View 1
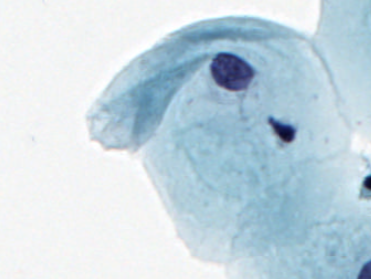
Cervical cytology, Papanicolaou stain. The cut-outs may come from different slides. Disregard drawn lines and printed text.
Finding: intermediate squamous cell(s)
Category: normal cellular component
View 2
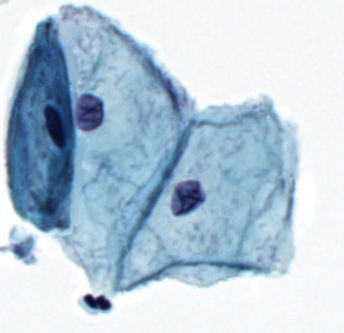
Finding: intermediate squamous cell(s)
Category: normal cellular component
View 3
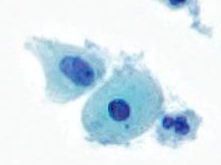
Finding: parabasal cell(s)
Category: normal cellular component
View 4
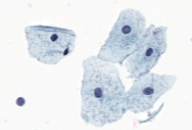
Finding: intermediate squamous cell(s)
Category: normal cellular component